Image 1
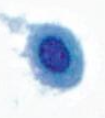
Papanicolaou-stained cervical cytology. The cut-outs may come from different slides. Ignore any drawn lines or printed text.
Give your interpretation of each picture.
Parabasal cell(s). Category: normal cellular component.
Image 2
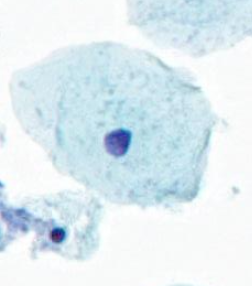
Seen here: intermediate squamous cell(s) (category: normal cellular component).
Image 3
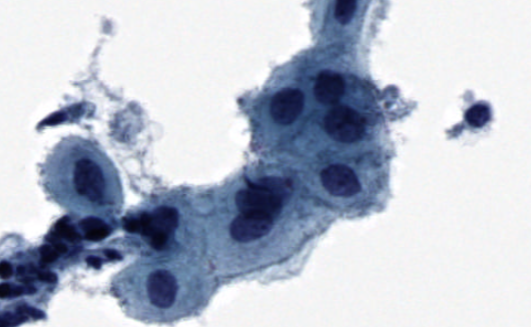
Squamous metaplasia.
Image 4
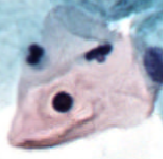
The finding here is superficial squamous cell(s).
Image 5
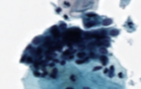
This shows endometrial cells.